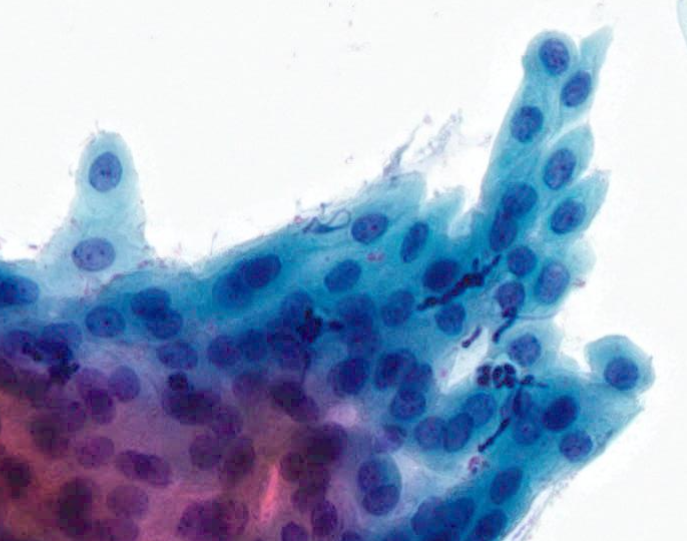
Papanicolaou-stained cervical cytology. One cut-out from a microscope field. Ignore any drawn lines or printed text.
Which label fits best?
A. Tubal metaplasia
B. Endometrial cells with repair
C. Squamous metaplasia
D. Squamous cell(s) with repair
C. Squamous metaplasia